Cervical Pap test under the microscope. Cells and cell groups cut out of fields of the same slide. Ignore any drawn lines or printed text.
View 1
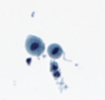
Finding: squamous metaplasia
Category: non-neoplastic finding
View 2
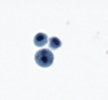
Finding: squamous metaplasia
Category: non-neoplastic finding
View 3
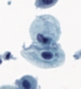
Finding: squamous metaplasia
Category: non-neoplastic finding